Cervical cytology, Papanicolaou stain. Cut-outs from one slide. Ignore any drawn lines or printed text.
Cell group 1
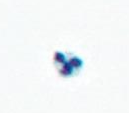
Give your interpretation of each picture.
This shows polymorphonuclear neutrophil(s).
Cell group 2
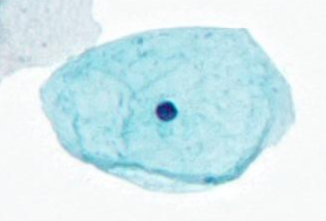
Interpretation: superficial squamous cell(s).
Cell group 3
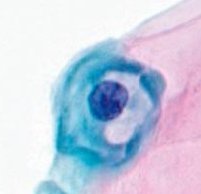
LSIL.
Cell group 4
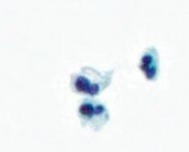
Read as polymorphonuclear neutrophil(s).
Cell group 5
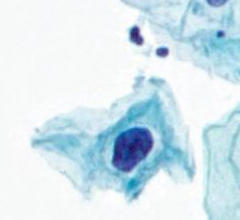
Interpretation: LSIL.
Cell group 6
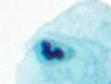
Read as polymorphonuclear neutrophil(s).
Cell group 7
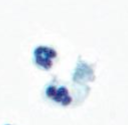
Interpretation: polymorphonuclear neutrophil(s).
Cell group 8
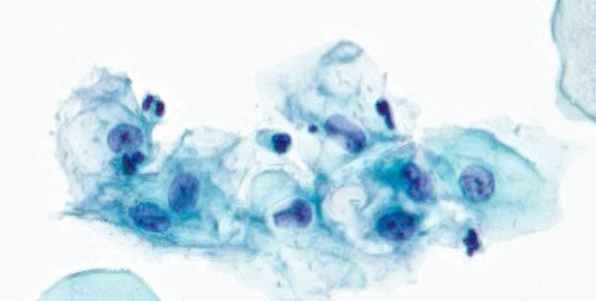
Interpretation: ASC-US.